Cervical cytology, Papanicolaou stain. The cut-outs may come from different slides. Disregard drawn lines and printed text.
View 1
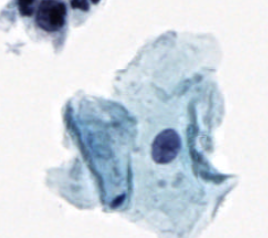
The finding here is intermediate squamous cell(s).
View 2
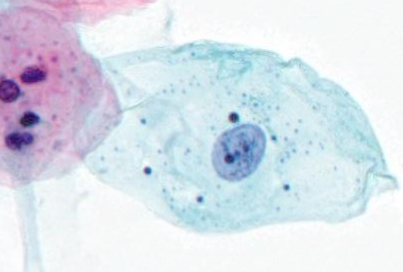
This shows atypical squamous cells of undetermined significance (ASC-US).
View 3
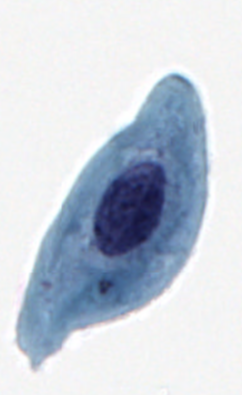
Seen here: squamous metaplasia (category: non-neoplastic finding).
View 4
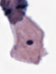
Superficial squamous cell(s). Category: normal cellular component.